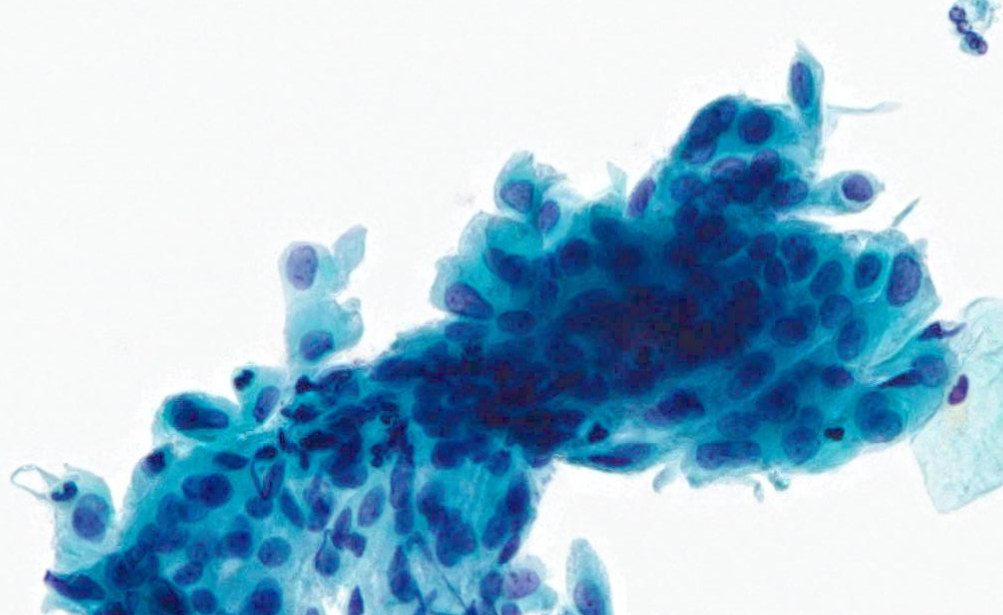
Papanicolaou-stained cervical cytology.
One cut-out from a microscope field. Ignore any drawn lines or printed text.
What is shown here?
This shows squamous metaplasia.